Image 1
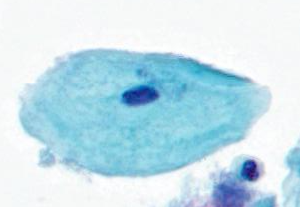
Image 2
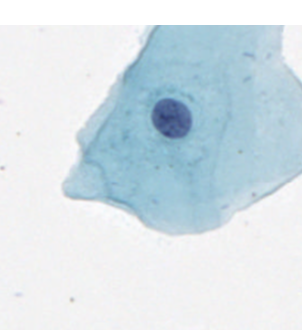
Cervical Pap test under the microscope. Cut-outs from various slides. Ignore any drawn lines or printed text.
Image 1: superficial squamous cell(s)
Image 2: intermediate squamous cell(s)